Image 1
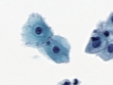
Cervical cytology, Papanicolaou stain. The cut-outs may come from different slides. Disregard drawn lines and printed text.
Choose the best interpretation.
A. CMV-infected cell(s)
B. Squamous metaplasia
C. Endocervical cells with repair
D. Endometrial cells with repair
B. Squamous metaplasia
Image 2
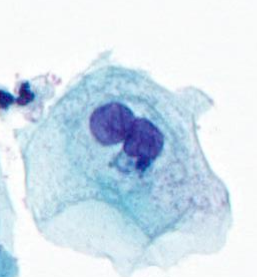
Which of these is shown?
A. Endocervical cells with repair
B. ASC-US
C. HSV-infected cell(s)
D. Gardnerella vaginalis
B. ASC-US
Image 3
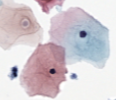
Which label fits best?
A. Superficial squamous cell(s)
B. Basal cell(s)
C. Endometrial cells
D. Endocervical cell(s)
A. Superficial squamous cell(s)